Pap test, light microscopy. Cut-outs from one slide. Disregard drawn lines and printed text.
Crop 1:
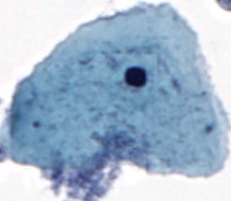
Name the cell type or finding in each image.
Seen here: superficial squamous cell(s) (category: normal cellular component).
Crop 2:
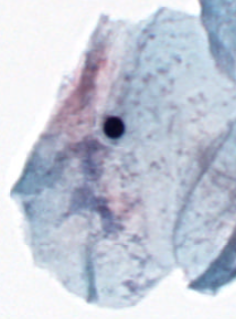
Interpretation: superficial squamous cell(s).
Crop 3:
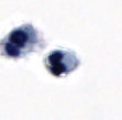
Read as polymorphonuclear neutrophil(s).
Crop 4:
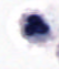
This shows polymorphonuclear neutrophil(s).
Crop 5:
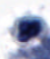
Interpretation: polymorphonuclear neutrophil(s).